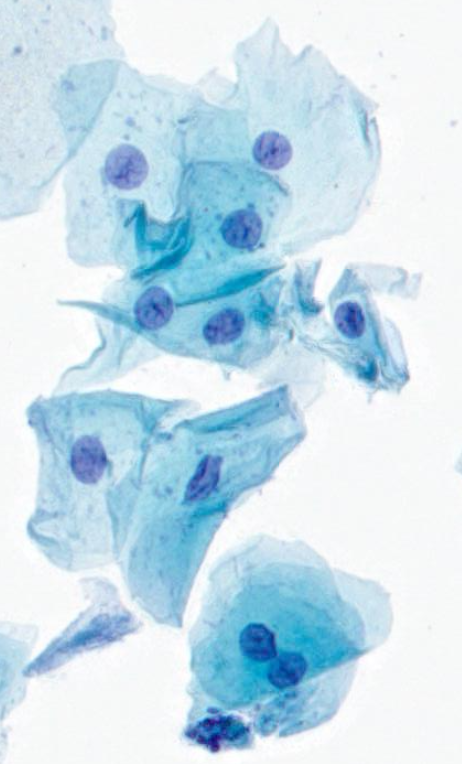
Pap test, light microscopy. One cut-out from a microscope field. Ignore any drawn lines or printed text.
Seen here: intermediate squamous cell(s) (category: normal cellular component).